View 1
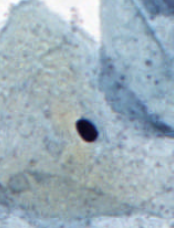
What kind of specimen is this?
Pap test, light microscopy.
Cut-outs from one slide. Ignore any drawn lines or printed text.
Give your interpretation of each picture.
Seen here: superficial squamous cell(s) (category: normal cellular component).
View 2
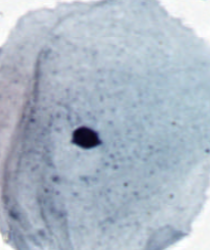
Read as superficial squamous cell(s).
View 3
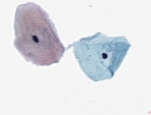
The finding here is superficial squamous cell(s).
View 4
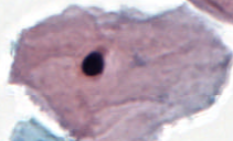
Superficial squamous cell(s).